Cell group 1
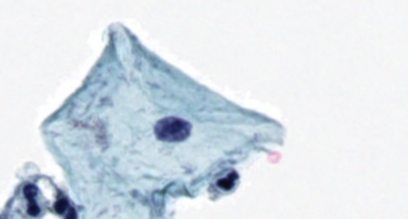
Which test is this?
Gynecologic cytology (Pap test).
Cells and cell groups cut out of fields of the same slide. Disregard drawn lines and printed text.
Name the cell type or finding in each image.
Intermediate squamous cell(s). Category: normal cellular component.
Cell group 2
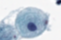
Interpretation: squamous metaplasia.
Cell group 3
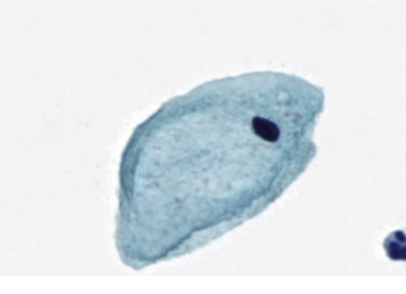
Superficial squamous cell(s). Category: normal cellular component.
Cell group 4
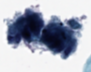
Seen here: endocervical glandular cell(s) (category: normal cellular component).